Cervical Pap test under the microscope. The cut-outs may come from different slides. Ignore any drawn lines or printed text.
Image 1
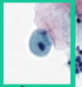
Squamous metaplasia. Category: non-neoplastic finding.
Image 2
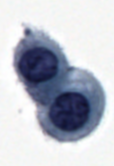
Seen here: atypical squamous cells, cannot exclude HSIL (ASC-H) (category: epithelial cell abnormality, squamous).
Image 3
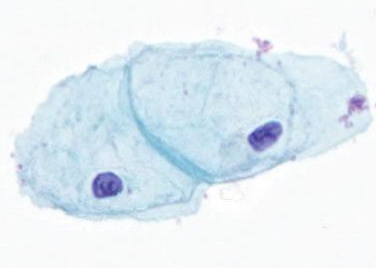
This shows intermediate squamous cell(s).
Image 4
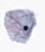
This shows superficial squamous cell(s).
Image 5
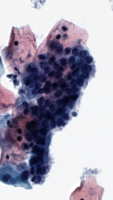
Endocervical cell(s). Category: normal cellular component.
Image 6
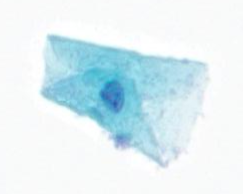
Read as intermediate squamous cell(s).
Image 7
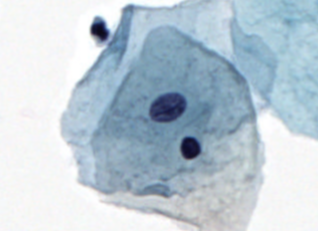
This shows intermediate squamous cell(s).
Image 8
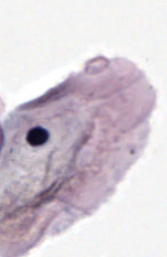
Superficial squamous cell(s).